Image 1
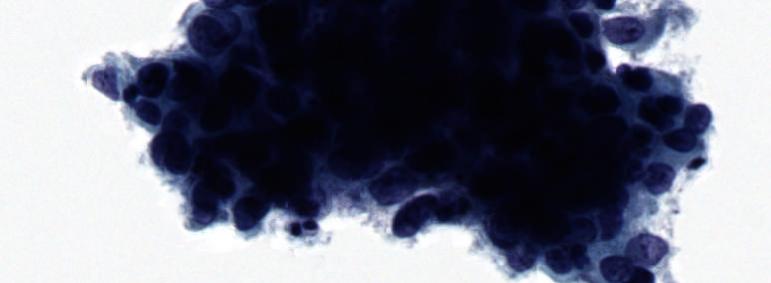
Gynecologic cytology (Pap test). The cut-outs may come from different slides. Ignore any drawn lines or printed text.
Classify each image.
ASC-H.
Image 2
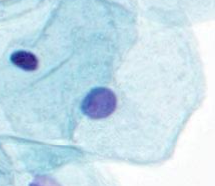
Interpretation: intermediate squamous cell(s).
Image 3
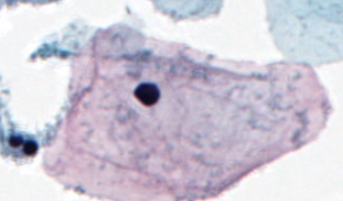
Read as superficial squamous cell(s).